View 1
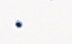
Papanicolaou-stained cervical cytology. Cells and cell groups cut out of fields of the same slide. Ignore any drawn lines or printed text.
This shows polymorphonuclear neutrophil(s).
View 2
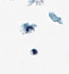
Read as polymorphonuclear neutrophil(s).
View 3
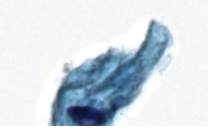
Seen here: intermediate squamous cell(s) (category: normal cellular component).
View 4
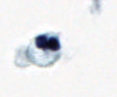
Read as polymorphonuclear neutrophil(s).